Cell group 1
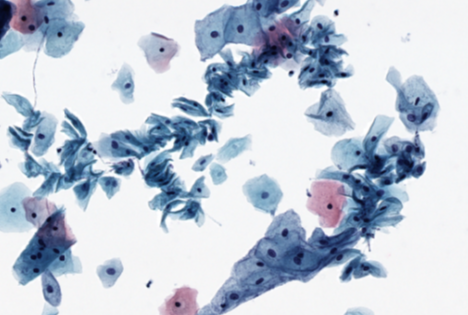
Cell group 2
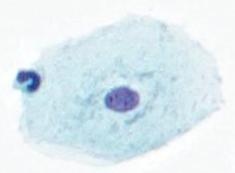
Pap test, light microscopy.
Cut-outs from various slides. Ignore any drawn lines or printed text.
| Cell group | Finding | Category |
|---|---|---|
| 1 | Candida spp. | organism |
| 2 | intermediate squamous cell(s) | normal cellular component |